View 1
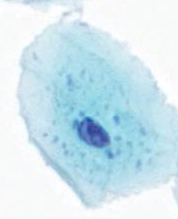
Papanicolaou-stained cervical cytology.
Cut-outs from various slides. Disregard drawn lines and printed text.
Read as intermediate squamous cell(s).
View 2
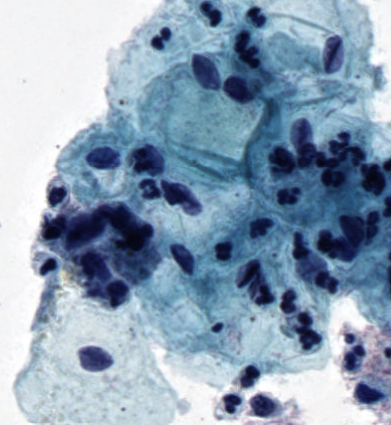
This shows intermediate squamous cell(s).
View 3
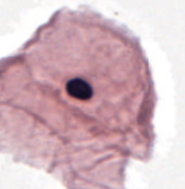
Superficial squamous cell(s). Category: normal cellular component.
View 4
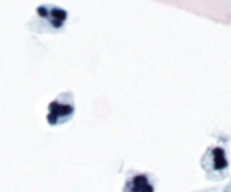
Read as neutrophil(s).
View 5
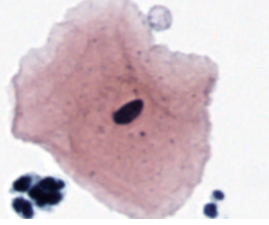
Superficial squamous cell(s).
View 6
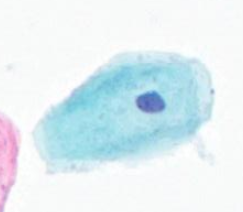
This shows intermediate squamous cell(s).